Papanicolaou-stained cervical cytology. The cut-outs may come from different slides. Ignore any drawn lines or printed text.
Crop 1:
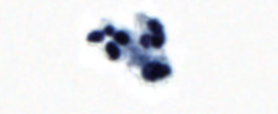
This shows polymorphonuclear neutrophil(s).
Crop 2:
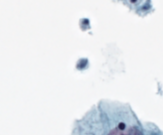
The finding here is Trichomonas vaginalis.
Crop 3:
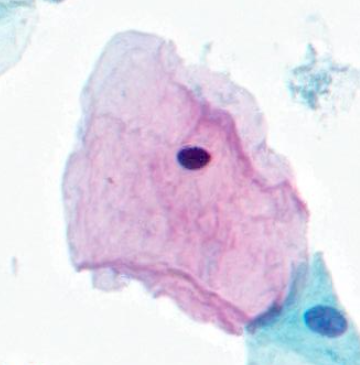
Read as superficial squamous cell(s).
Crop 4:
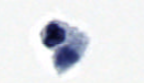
The finding here is polymorphonuclear neutrophil(s).
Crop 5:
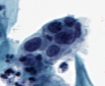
ASC-H.
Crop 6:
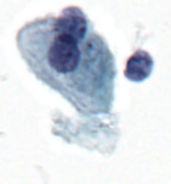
Parabasal cell(s).
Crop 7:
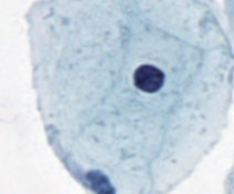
The finding here is intermediate squamous cell(s).
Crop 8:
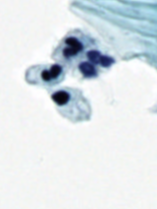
Interpretation: polymorphonuclear neutrophil(s).